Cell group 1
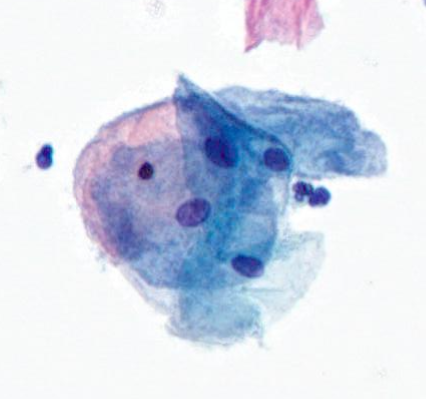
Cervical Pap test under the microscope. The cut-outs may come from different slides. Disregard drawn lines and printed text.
Read as Gardnerella vaginalis (shift in flora suggestive of bacterial vaginosis).
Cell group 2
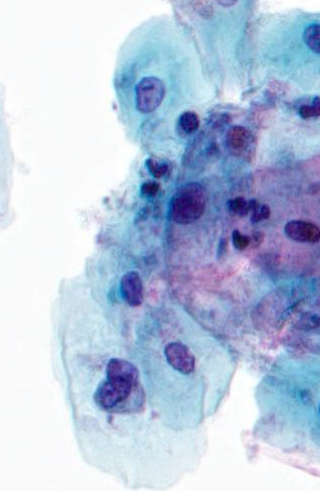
LSIL.
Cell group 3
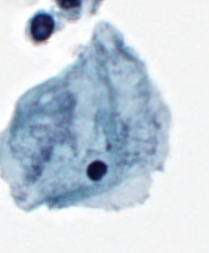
Interpretation: superficial squamous cell(s).
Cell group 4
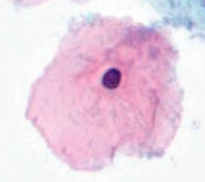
Interpretation: superficial squamous cell(s).
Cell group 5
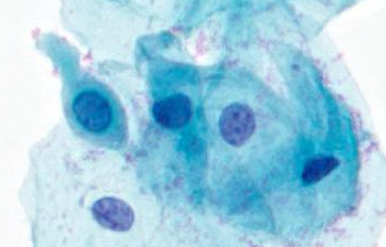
Seen here: squamous metaplasia (category: non-neoplastic finding).
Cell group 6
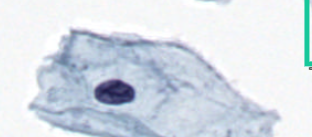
Read as intermediate squamous cell(s).